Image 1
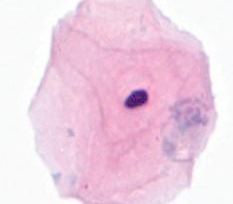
Cervical cytology, Papanicolaou stain.
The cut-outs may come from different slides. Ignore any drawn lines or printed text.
Interpretation: superficial squamous cell(s).
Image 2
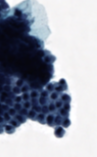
Endocervical cell(s). Category: normal cellular component.
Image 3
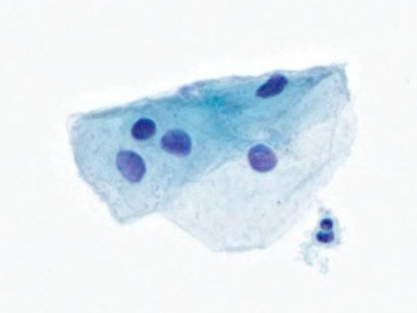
Read as intermediate squamous cell(s).
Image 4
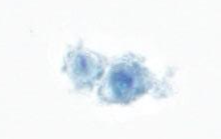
Read as Trichomonas vaginalis.
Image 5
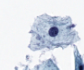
Interpretation: intermediate squamous cell(s).
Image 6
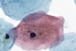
Seen here: superficial squamous cell(s) (category: normal cellular component).